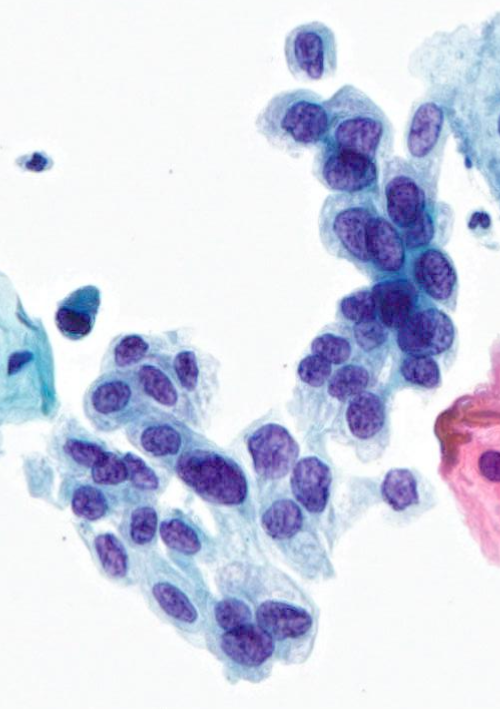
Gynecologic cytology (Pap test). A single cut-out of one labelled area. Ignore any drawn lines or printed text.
Read as high-grade squamous intraepithelial lesion (HSIL).